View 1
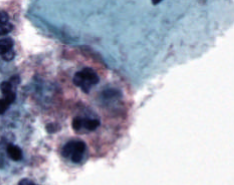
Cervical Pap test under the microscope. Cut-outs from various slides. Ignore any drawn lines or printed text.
{"finding": "Trichomonas vaginalis", "category": "organism"}
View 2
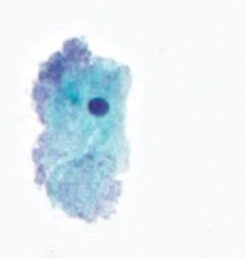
{"finding": "Gardnerella vaginalis", "category": "organism"}
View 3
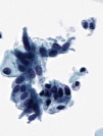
{"finding": "endocervical cell(s)", "category": "normal cellular component"}
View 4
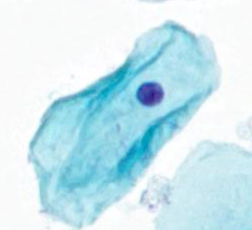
{"finding": "superficial squamous cell(s)", "category": "normal cellular component"}
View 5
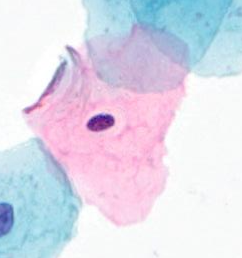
{"finding": "superficial squamous cell(s)", "category": "normal cellular component"}
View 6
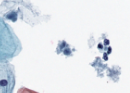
{"finding": "Trichomonas vaginalis", "category": "organism"}